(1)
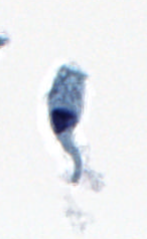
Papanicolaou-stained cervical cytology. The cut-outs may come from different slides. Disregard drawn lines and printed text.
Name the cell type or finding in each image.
LSIL.
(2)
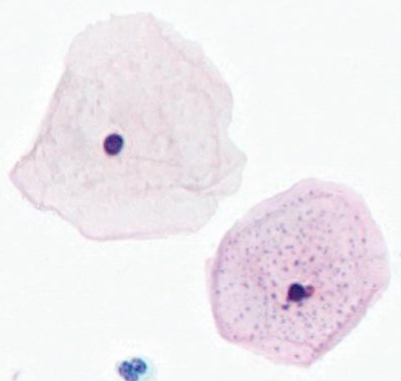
Superficial squamous cell(s).
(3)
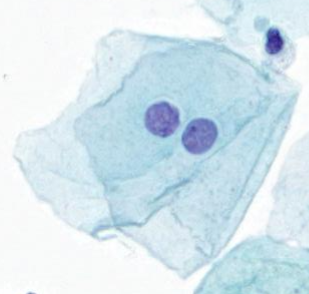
Intermediate squamous cell(s). Category: normal cellular component.